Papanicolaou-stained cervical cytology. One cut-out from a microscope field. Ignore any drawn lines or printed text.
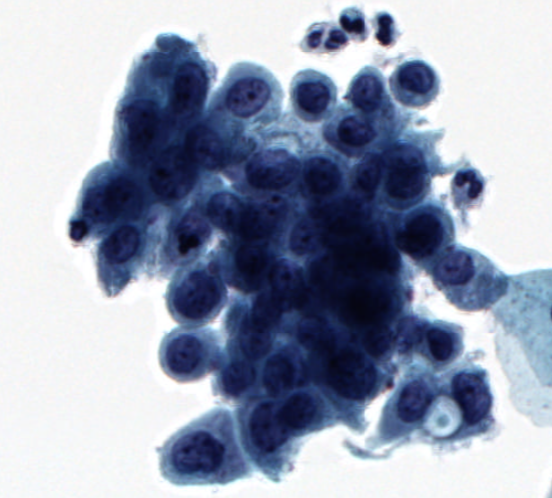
ASC-H. Category: epithelial cell abnormality, squamous.